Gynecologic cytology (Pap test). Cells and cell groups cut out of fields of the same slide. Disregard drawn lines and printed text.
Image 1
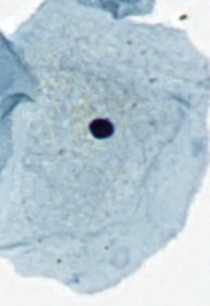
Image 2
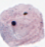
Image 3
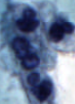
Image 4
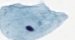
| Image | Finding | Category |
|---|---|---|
| 1 | superficial squamous cell(s) | normal cellular component |
| 2 | superficial squamous cell(s) | normal cellular component |
| 3 | neutrophil(s) | - |
| 4 | superficial squamous cell(s) | normal cellular component |